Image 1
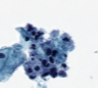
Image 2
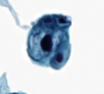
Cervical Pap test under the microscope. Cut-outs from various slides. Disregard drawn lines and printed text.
Image 1: neutrophil(s)
Image 2: low-grade squamous intraepithelial lesion (LSIL)